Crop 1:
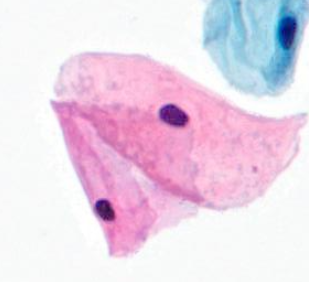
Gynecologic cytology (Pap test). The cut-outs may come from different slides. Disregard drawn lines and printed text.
The finding here is superficial squamous cell(s).
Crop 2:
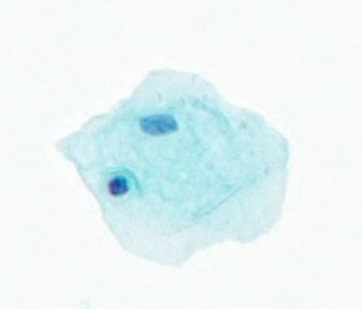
The finding here is superficial squamous cell(s).